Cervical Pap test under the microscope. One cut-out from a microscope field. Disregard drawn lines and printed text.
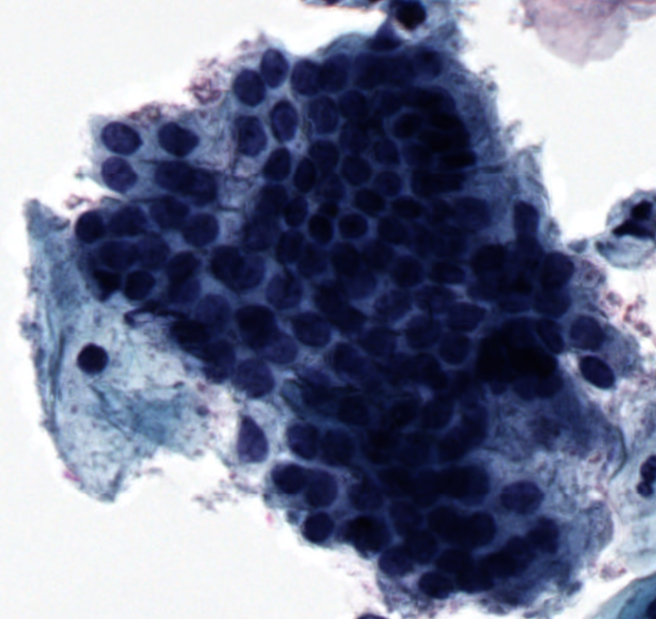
Finding: endocervical cell(s)
Category: normal cellular component